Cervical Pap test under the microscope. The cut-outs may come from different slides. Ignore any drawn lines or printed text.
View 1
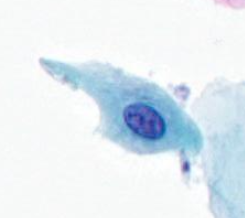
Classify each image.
Read as squamous metaplasia.
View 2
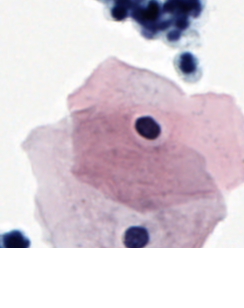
The finding here is superficial squamous cell(s).
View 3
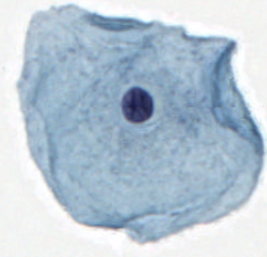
Read as intermediate squamous cell(s).